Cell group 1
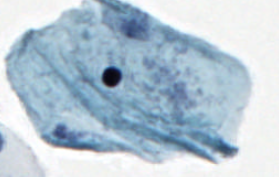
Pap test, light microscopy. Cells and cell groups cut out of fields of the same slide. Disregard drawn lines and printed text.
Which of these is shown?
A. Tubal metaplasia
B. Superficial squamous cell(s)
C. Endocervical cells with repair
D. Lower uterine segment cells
B. Superficial squamous cell(s)
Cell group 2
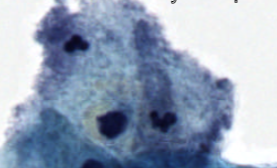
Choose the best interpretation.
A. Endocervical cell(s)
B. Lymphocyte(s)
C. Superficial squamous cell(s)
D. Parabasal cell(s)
C. Superficial squamous cell(s)
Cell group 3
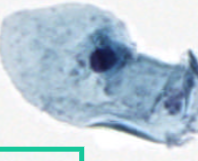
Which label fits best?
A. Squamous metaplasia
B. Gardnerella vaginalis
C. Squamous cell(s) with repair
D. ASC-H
B. Gardnerella vaginalis